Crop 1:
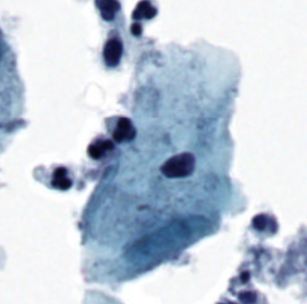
Cervical cytology, Papanicolaou stain.
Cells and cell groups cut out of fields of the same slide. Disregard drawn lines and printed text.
Finding: Gardnerella vaginalis (shift in flora suggestive of bacterial vaginosis)
Category: organism
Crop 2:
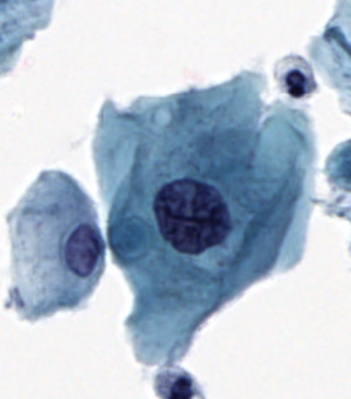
Finding: atypical squamous cells of undetermined significance (ASC-US)
Category: epithelial cell abnormality, squamous
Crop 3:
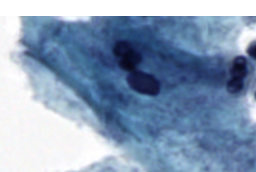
Finding: superficial squamous cell(s)
Category: normal cellular component
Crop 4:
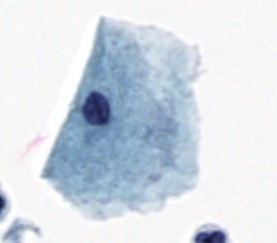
Finding: intermediate squamous cell(s)
Category: normal cellular component
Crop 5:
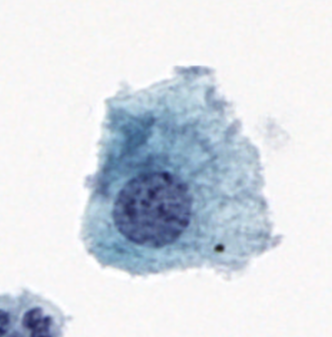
Finding: Gardnerella vaginalis (shift in flora suggestive of bacterial vaginosis)
Category: organism
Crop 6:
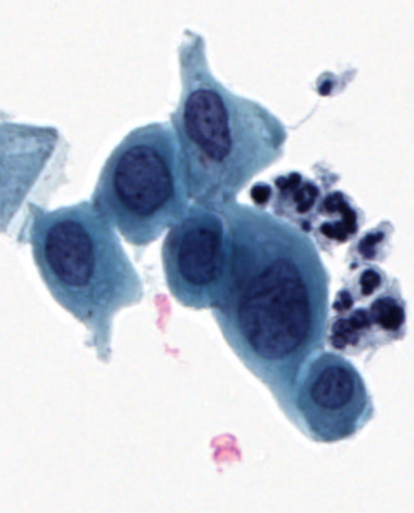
Finding: atypical squamous cells, cannot exclude HSIL (ASC-H)
Category: epithelial cell abnormality, squamous
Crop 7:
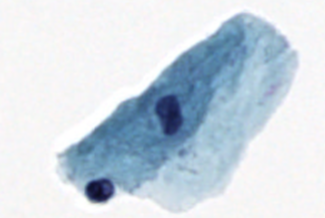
Finding: intermediate squamous cell(s)
Category: normal cellular component
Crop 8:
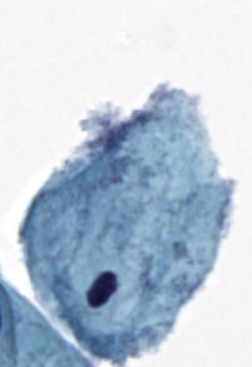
Finding: Gardnerella vaginalis (shift in flora suggestive of bacterial vaginosis)
Category: organism